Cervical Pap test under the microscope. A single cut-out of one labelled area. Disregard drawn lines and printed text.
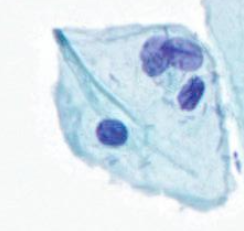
Intermediate squamous cell(s). Category: normal cellular component.